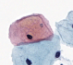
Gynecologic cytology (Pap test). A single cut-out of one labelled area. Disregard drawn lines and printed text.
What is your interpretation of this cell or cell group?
Seen here: superficial squamous cell(s) (category: normal cellular component).